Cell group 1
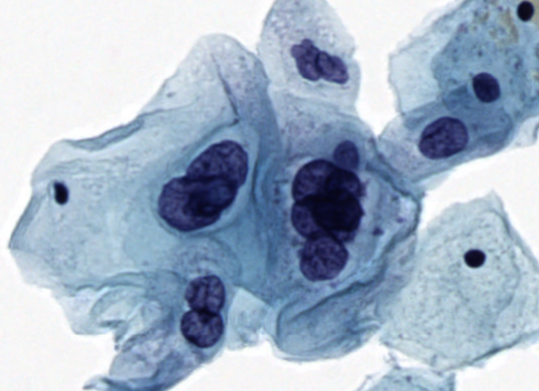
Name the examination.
Cervical cytology, Papanicolaou stain.
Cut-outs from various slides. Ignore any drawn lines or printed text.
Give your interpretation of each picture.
Seen here: low-grade squamous intraepithelial lesion (LSIL) (category: epithelial cell abnormality, squamous).
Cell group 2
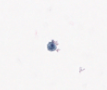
Seen here: Trichomonas vaginalis (category: organism).
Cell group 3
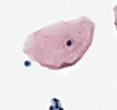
This shows superficial squamous cell(s).